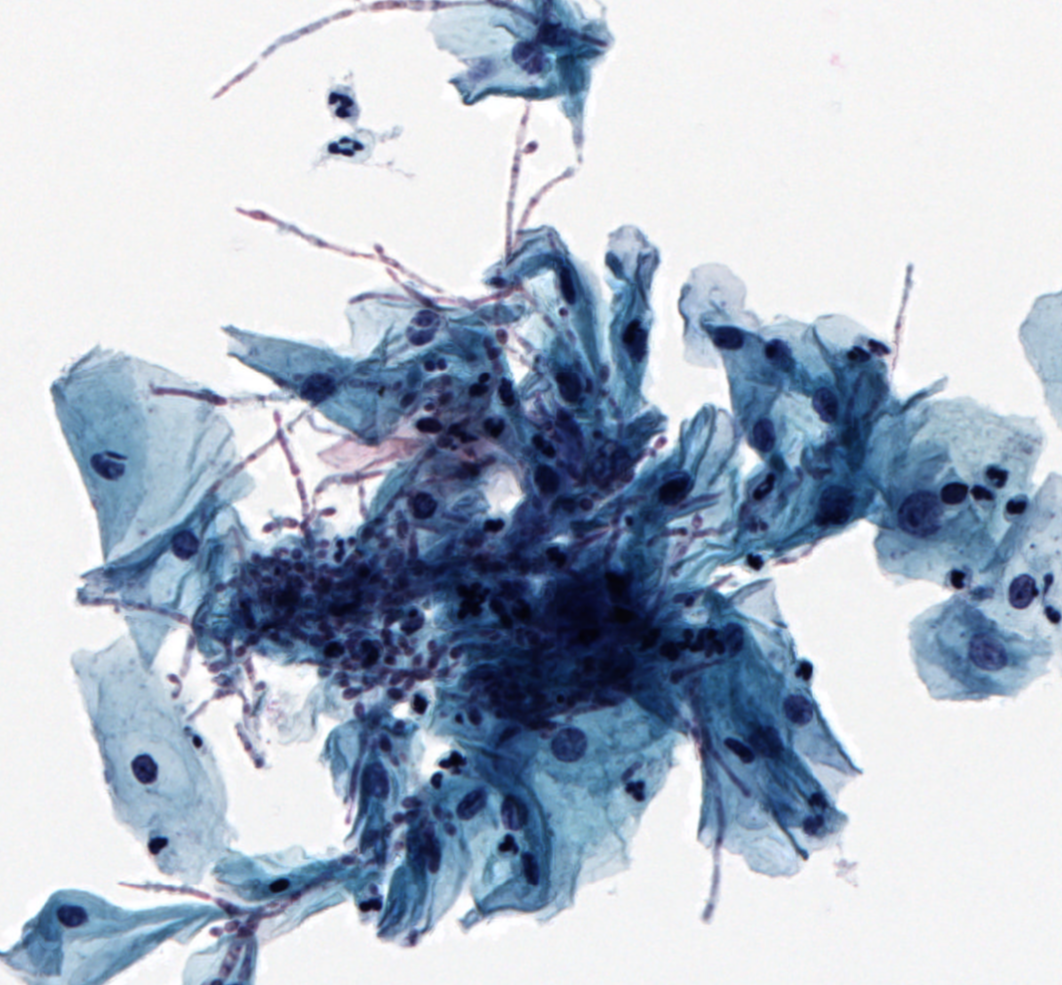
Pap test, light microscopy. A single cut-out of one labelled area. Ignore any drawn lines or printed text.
This shows Candida spp.